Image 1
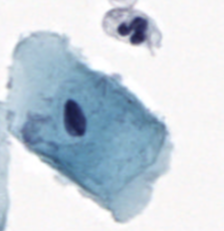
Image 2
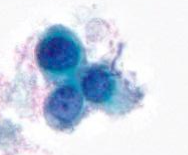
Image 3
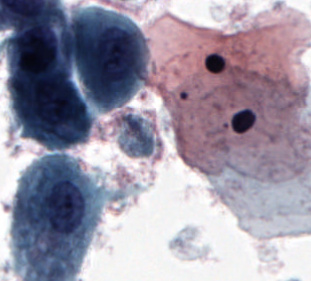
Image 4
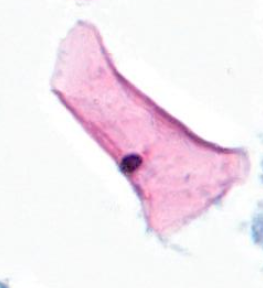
Papanicolaou-stained cervical cytology.
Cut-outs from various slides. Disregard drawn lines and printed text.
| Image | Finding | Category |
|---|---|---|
| 1 | intermediate squamous cell(s) | normal cellular component |
| 2 | high-grade squamous intraepithelial lesion (HSIL) | epithelial cell abnormality, squamous |
| 3 | Trichomonas vaginalis | organism |
| 4 | superficial squamous cell(s) | normal cellular component |